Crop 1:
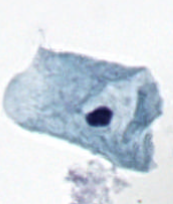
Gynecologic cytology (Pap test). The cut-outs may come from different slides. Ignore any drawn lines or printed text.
Read as intermediate squamous cell(s).
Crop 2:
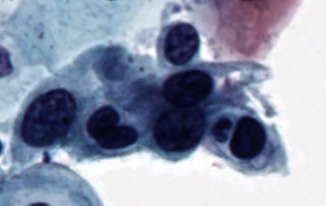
High-grade squamous intraepithelial lesion (HSIL).
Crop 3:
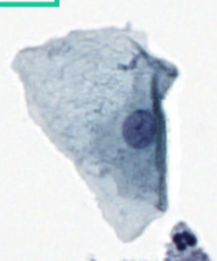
This shows intermediate squamous cell(s).